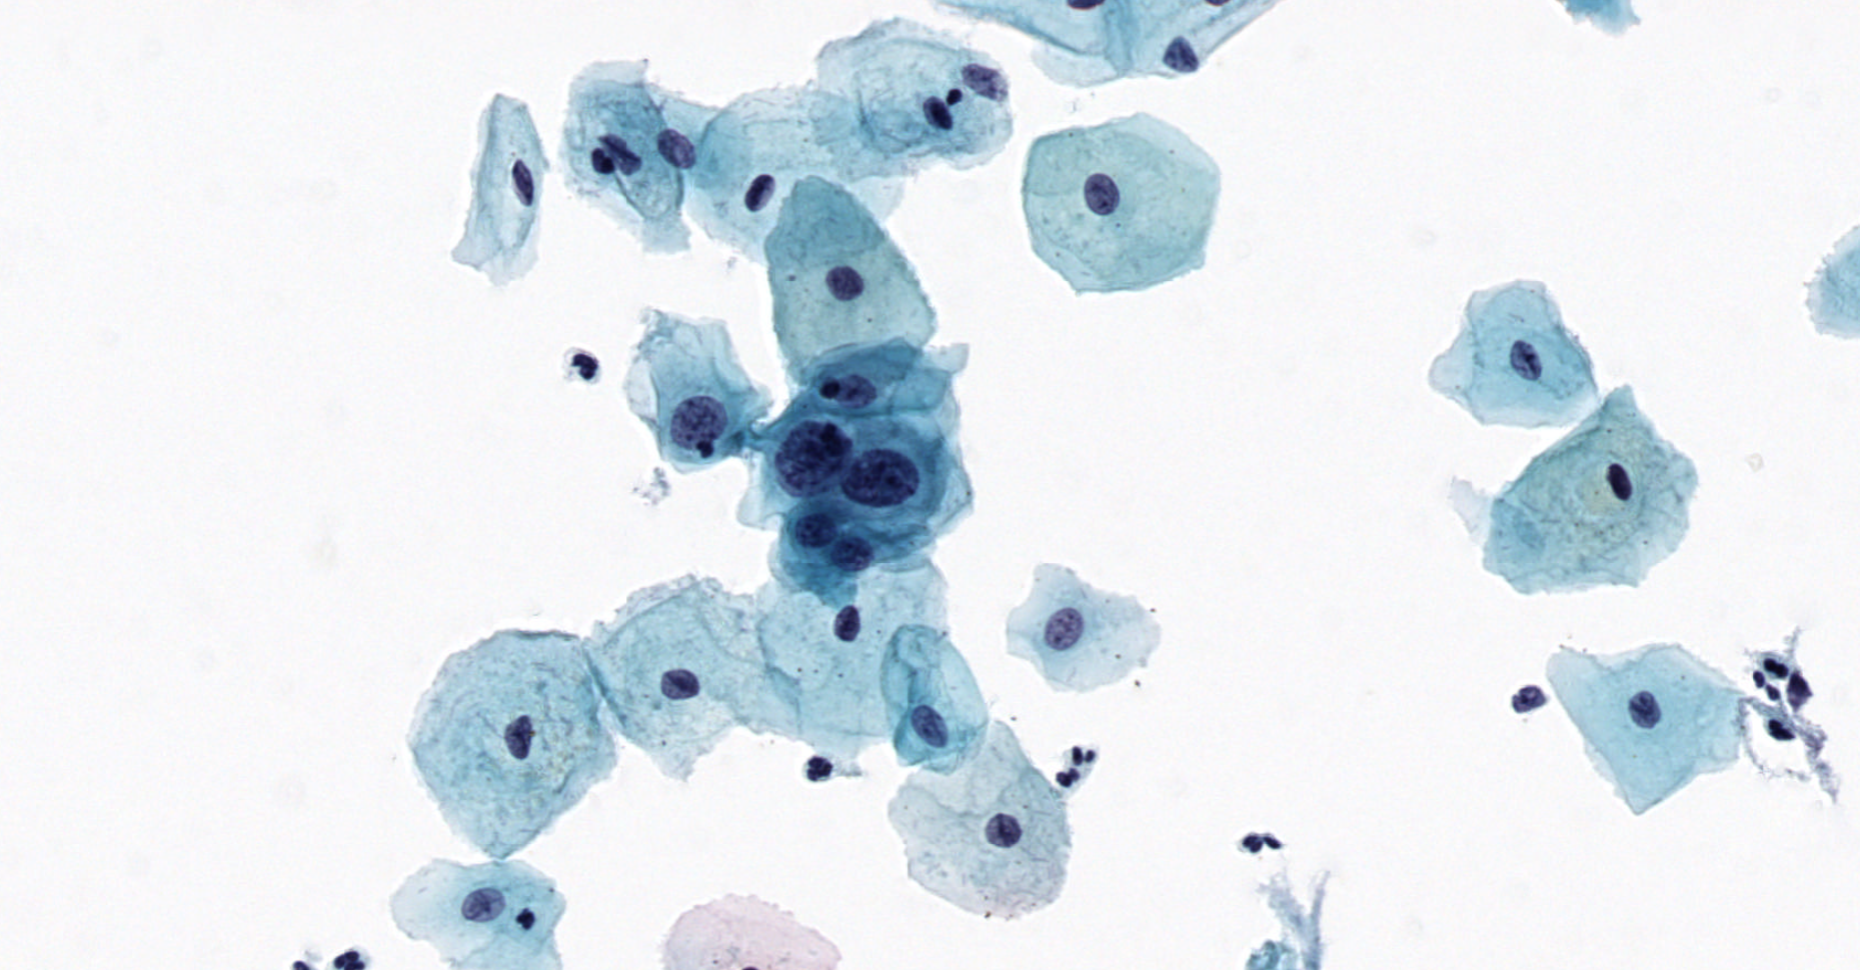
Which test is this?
Gynecologic cytology (Pap test).
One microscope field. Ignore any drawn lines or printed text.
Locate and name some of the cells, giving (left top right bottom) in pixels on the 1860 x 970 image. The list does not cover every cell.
1. ASC-H: (592 309 1066 602)
2. Low-grade squamous intraepithelial lesion (LSIL): (693 322 1045 613)